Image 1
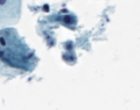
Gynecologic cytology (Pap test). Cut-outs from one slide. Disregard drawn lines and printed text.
Interpretation: Trichomonas vaginalis.
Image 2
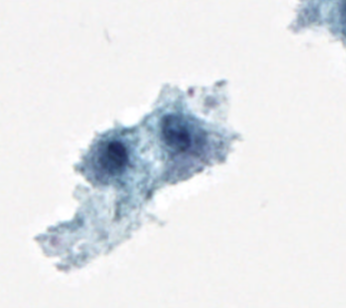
Trichomonas vaginalis.
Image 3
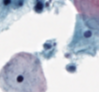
The finding here is Trichomonas vaginalis.
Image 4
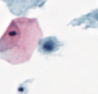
This shows Trichomonas vaginalis.
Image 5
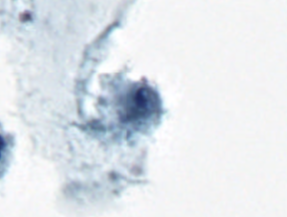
Seen here: Trichomonas vaginalis (category: organism).
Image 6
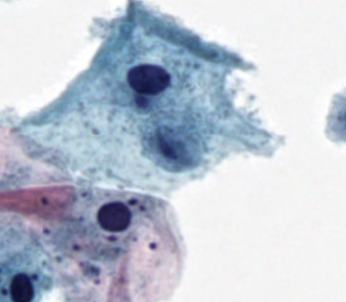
Seen here: Trichomonas vaginalis (category: organism).